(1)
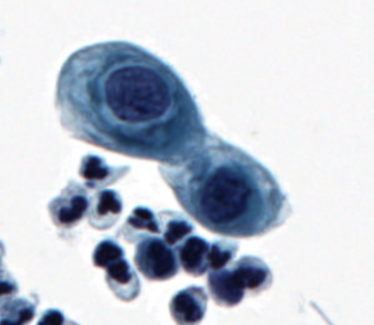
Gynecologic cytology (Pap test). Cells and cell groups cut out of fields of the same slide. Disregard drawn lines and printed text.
Finding: squamous metaplasia
Category: non-neoplastic finding
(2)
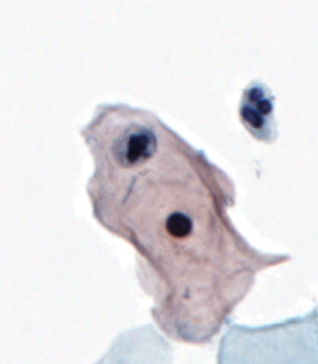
Finding: superficial squamous cell(s)
Category: normal cellular component
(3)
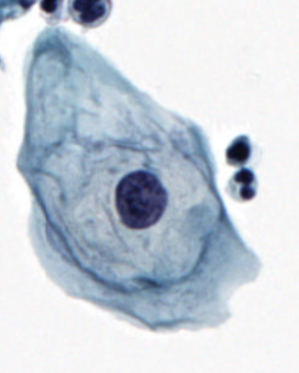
Finding: ASC-US
Category: epithelial cell abnormality, squamous
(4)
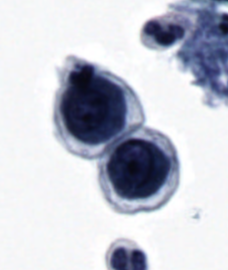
Finding: ASC-H
Category: epithelial cell abnormality, squamous
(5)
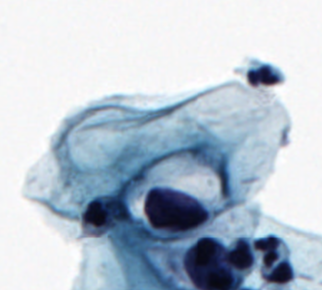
Finding: LSIL
Category: epithelial cell abnormality, squamous
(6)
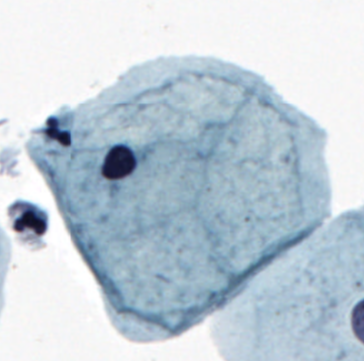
Finding: superficial squamous cell(s)
Category: normal cellular component
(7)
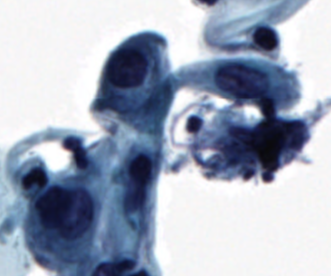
Finding: squamous metaplasia
Category: non-neoplastic finding
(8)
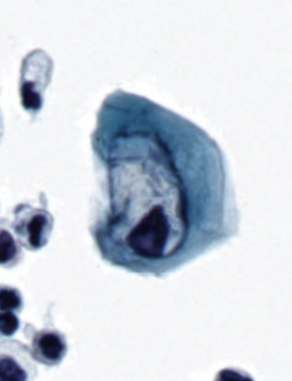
Finding: ASC-US
Category: epithelial cell abnormality, squamous